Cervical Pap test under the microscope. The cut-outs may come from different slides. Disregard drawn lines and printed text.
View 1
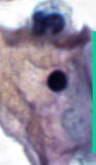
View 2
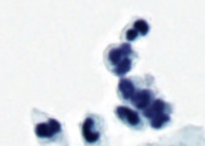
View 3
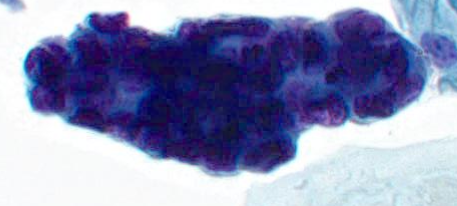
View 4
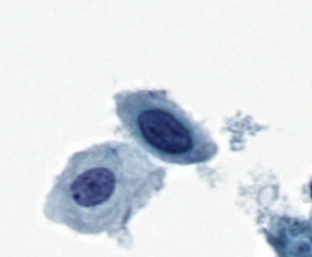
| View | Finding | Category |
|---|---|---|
| 1 | superficial squamous cell(s) | normal cellular component |
| 2 | polymorphonuclear neutrophil(s) | - |
| 3 | HSIL | epithelial cell abnormality, squamous |
| 4 | squamous metaplasia | non-neoplastic finding |